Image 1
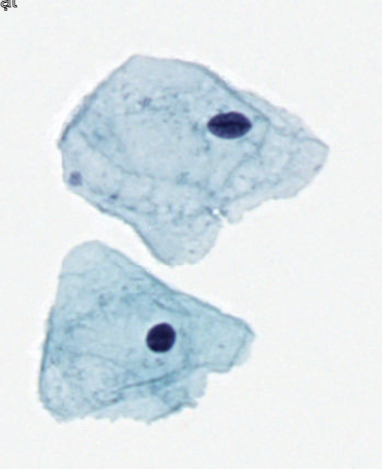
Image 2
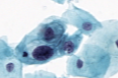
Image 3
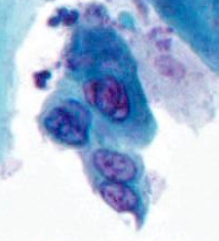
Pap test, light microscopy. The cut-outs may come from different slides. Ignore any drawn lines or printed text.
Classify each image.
Image 1: intermediate squamous cell(s)
Image 2: LSIL
Image 3: ASC-H